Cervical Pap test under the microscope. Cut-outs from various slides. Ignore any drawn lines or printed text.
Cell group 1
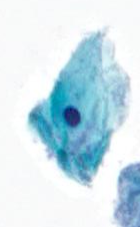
Read as superficial squamous cell(s).
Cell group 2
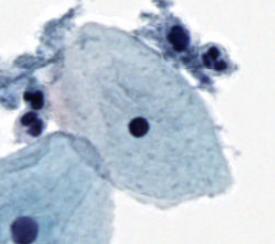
Interpretation: superficial squamous cell(s).
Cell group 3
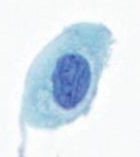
Atypical squamous cells, cannot exclude HSIL (ASC-H).
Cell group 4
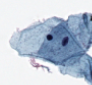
The finding here is intermediate squamous cell(s).
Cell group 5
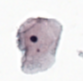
Superficial squamous cell(s).